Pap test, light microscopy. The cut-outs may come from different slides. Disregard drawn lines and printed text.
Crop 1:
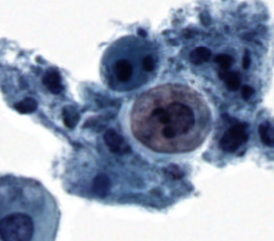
Read as squamous metaplasia.
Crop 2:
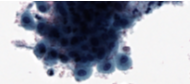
Seen here: parabasal cell(s) (category: normal cellular component).
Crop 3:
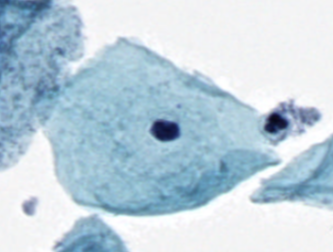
This shows intermediate squamous cell(s).
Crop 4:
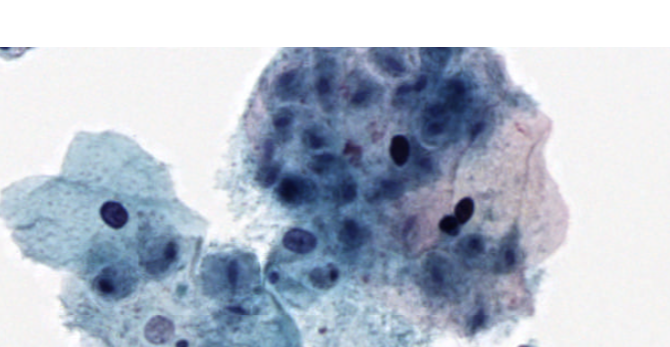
Seen here: shift in flora suggestive of bacterial vaginosis (category: organism).
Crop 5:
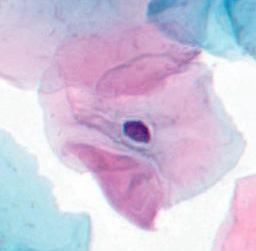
Superficial squamous cell(s).
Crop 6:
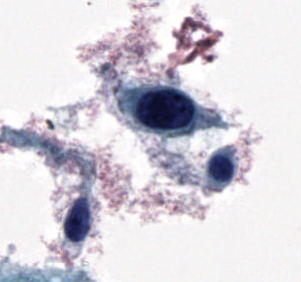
Interpretation: high-grade squamous intraepithelial lesion (HSIL).